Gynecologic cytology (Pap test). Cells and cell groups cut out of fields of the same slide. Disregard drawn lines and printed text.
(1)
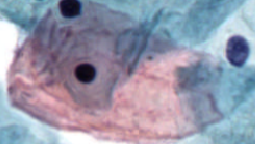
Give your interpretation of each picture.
This shows superficial squamous cell(s).
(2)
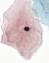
Interpretation: superficial squamous cell(s).